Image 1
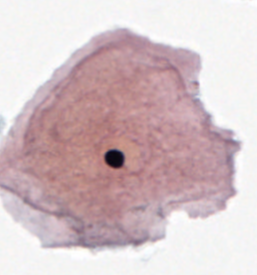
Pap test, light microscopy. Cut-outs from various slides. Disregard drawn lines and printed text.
This shows superficial squamous cell(s).
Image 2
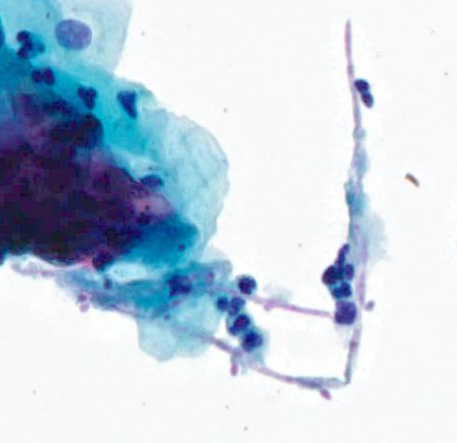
The finding here is Candida spp.
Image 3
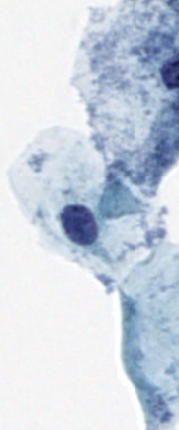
Read as intermediate squamous cell(s).
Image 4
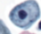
Interpretation: parabasal cell(s).